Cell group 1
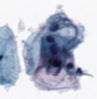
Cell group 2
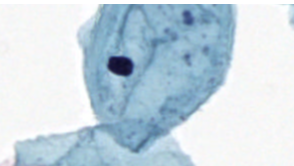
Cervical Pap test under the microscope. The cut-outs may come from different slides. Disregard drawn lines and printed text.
Cell group 1: intermediate squamous cell(s)
Cell group 2: superficial squamous cell(s)